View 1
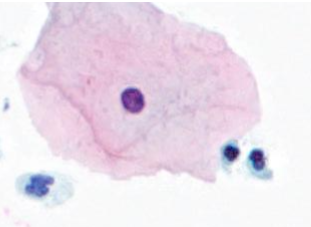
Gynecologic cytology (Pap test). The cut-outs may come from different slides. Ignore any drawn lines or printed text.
Finding: superficial squamous cell(s)
Category: normal cellular component
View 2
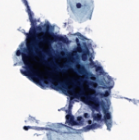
Finding: Gardnerella vaginalis (shift in flora suggestive of bacterial vaginosis)
Category: organism
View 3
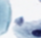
Finding: Trichomonas vaginalis
Category: organism